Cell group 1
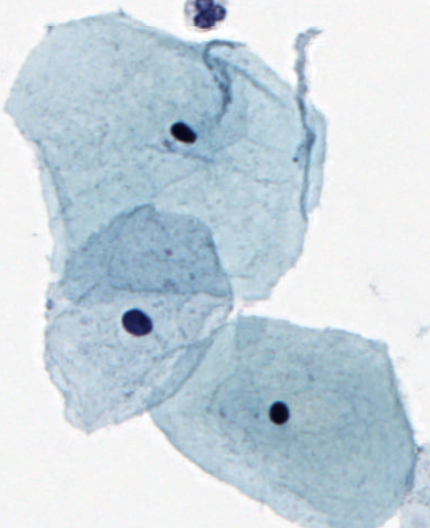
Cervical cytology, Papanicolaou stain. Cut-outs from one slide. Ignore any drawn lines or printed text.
Read as superficial squamous cell(s).
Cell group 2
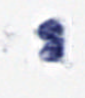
The finding here is polymorphonuclear neutrophil(s).
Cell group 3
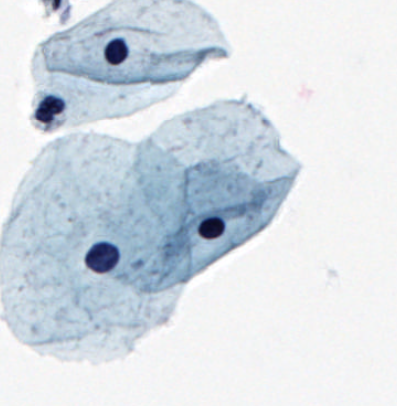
Intermediate squamous cell(s).
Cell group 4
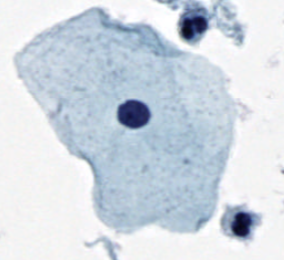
This shows intermediate squamous cell(s).
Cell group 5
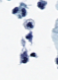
Read as polymorphonuclear neutrophil(s).